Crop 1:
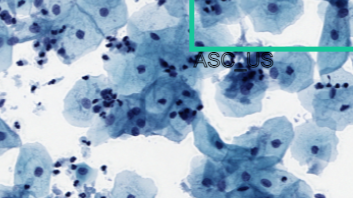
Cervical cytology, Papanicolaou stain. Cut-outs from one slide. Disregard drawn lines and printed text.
This shows intermediate squamous cell(s).
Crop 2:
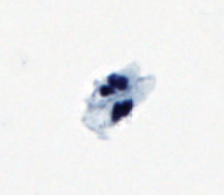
Polymorphonuclear neutrophil(s).
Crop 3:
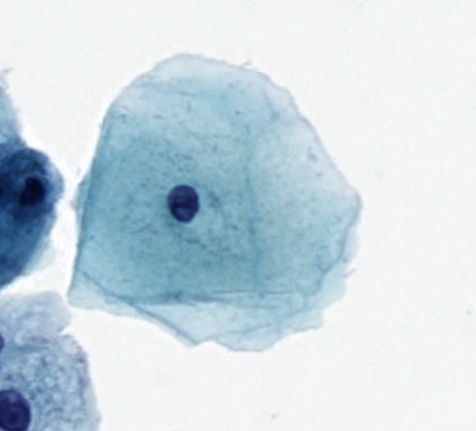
Intermediate squamous cell(s).
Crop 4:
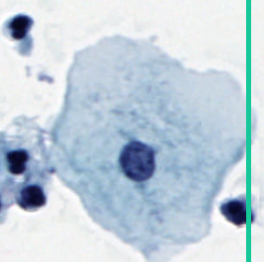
The finding here is intermediate squamous cell(s).
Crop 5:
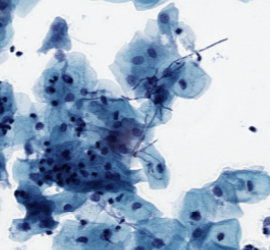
Interpretation: fungal organisms morphologically consistent with Candida spp.
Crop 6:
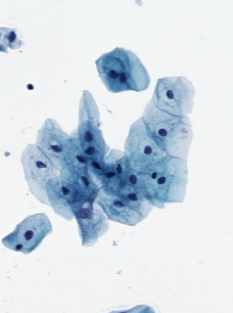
Intermediate squamous cell(s).
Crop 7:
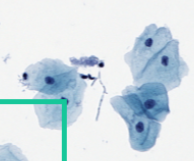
Fungal organisms morphologically consistent with Candida spp. Category: organism.
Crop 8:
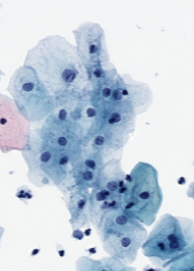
Intermediate squamous cell(s).